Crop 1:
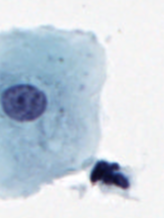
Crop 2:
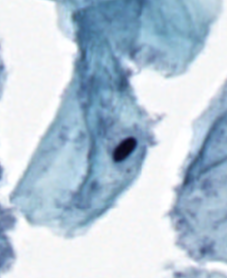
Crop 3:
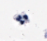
Pap test, light microscopy.
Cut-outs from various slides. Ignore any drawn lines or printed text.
Crop 1: intermediate squamous cell(s)
Crop 2: superficial squamous cell(s)
Crop 3: neutrophil(s)